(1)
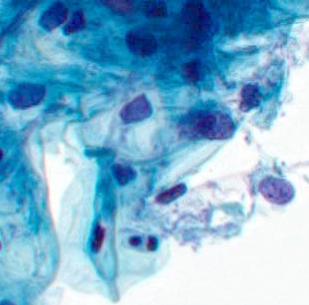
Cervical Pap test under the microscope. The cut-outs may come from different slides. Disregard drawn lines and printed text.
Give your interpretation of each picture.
Fungal organisms morphologically consistent with Candida spp.
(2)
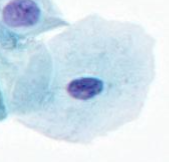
This shows intermediate squamous cell(s).
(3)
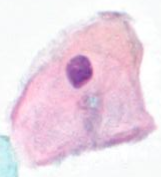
Keratotic change.